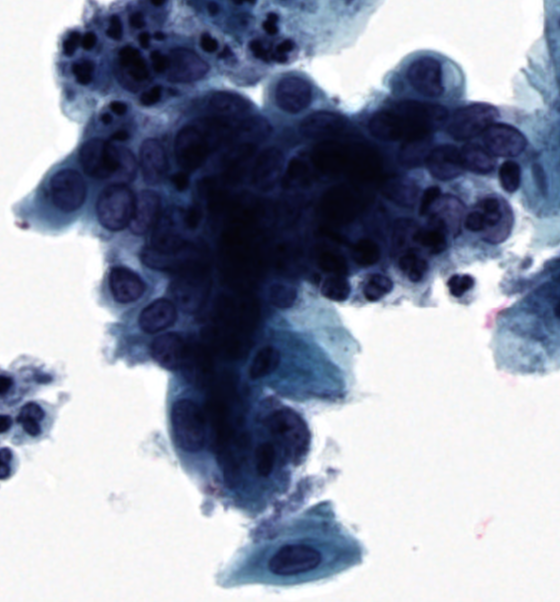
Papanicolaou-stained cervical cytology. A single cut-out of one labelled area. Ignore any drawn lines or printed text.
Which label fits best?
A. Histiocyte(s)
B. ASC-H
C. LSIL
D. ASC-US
B. ASC-H